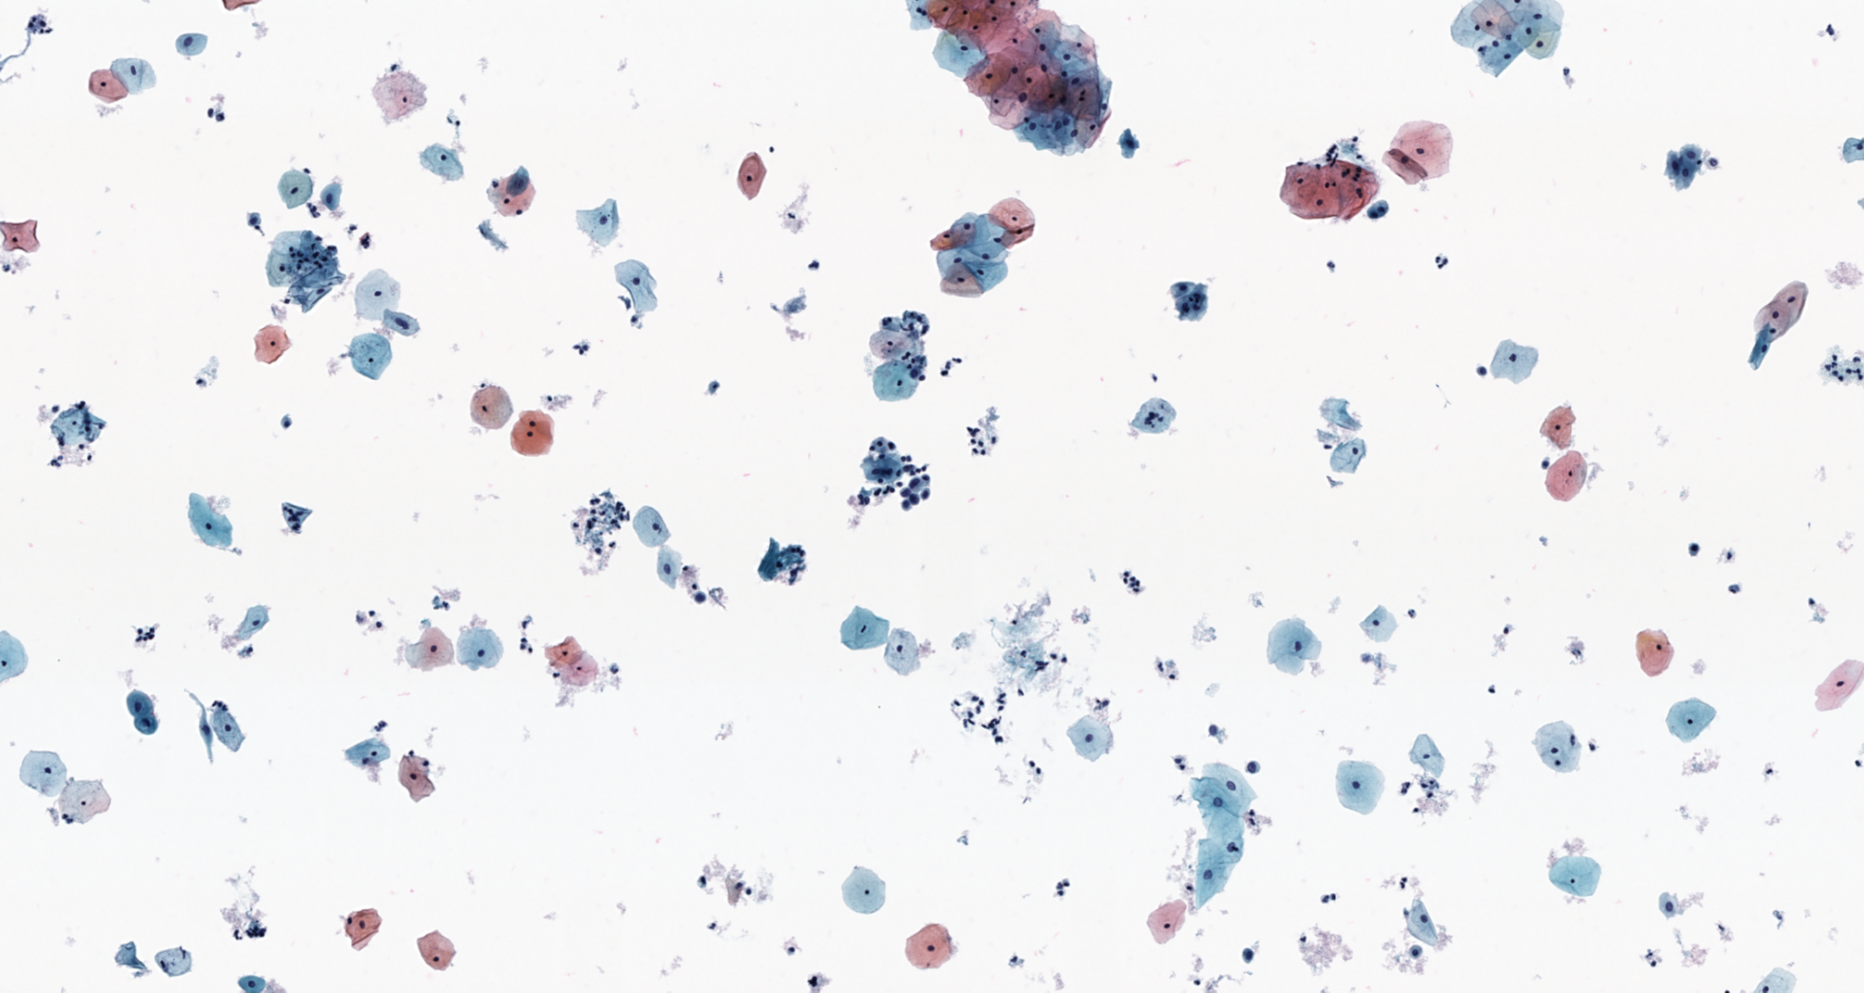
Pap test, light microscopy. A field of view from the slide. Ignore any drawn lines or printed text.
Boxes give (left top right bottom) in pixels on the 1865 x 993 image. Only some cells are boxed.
- (106 678 187 752): parabasal cell(s)
- (787 406 1009 556): HSIL
- (913 662 1060 769): polymorphonuclear neutrophil(s)
- (1631 114 1745 224): parabasal cell(s)